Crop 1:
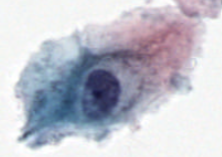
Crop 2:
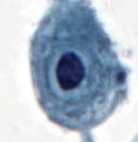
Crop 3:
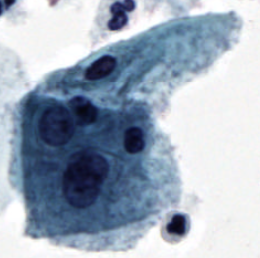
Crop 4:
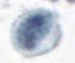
Cervical Pap test under the microscope.
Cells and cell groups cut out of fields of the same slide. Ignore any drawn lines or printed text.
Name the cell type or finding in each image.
Crop 1: squamous cell(s) with repair
Crop 2: parabasal cell(s)
Crop 3: squamous metaplasia
Crop 4: Trichomonas vaginalis